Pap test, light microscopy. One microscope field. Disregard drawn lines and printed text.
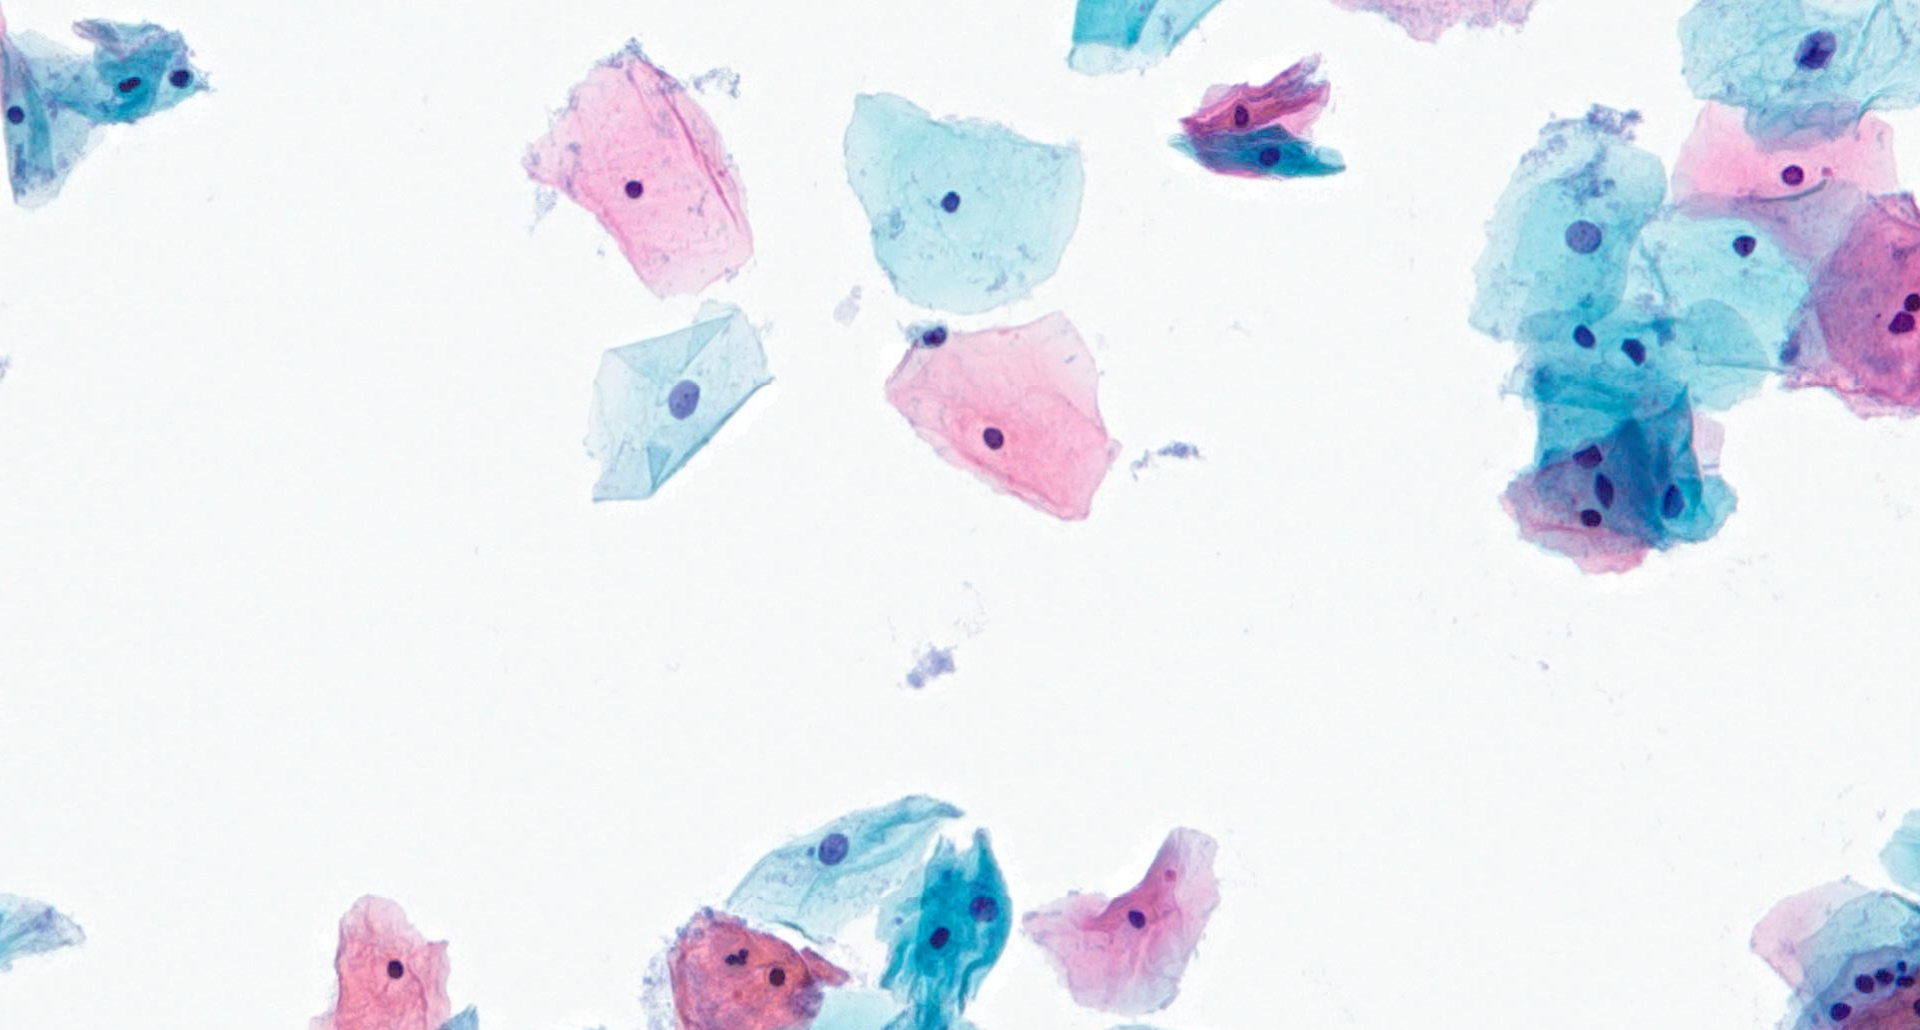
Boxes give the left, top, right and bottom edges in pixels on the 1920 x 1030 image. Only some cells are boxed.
1. Intermediate squamous cell(s): left=546, top=291, right=803, bottom=561
2. Superficial squamous cell(s): left=1150, top=31, right=1390, bottom=245
3. Intermediate squamous cell(s): left=1394, top=58, right=1685, bottom=417